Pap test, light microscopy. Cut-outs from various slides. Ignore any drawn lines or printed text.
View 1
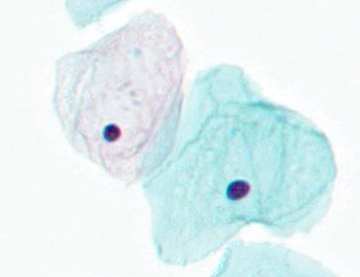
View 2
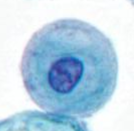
View 1: superficial squamous cell(s)
View 2: parabasal cell(s)